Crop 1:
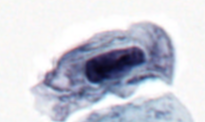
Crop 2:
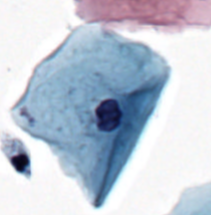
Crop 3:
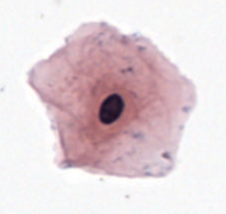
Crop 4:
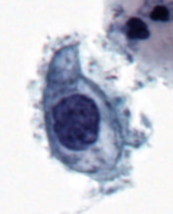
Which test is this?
Papanicolaou-stained cervical cytology.
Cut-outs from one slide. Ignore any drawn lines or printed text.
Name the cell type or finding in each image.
Crop 1: low-grade squamous intraepithelial lesion (LSIL)
Crop 2: intermediate squamous cell(s)
Crop 3: superficial squamous cell(s)
Crop 4: HSIL